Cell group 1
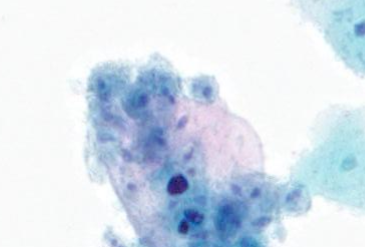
Pap test, light microscopy.
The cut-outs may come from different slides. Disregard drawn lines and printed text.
Finding: Trichomonas vaginalis
Category: organism
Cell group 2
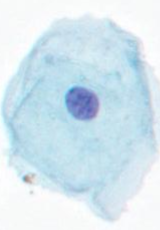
Finding: intermediate squamous cell(s)
Category: normal cellular component
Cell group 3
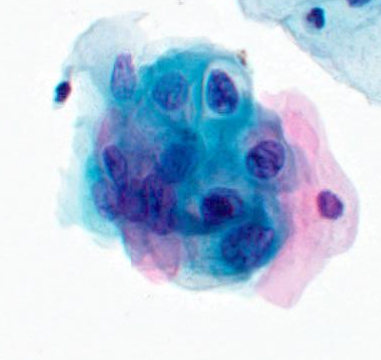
Finding: atypical squamous cells of undetermined significance (ASC-US)
Category: epithelial cell abnormality, squamous